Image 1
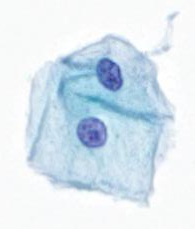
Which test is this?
Gynecologic cytology (Pap test).
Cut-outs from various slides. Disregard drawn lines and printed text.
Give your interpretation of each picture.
Read as intermediate squamous cell(s).
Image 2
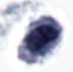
This shows high-grade squamous intraepithelial lesion (HSIL).
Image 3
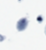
The finding here is Trichomonas vaginalis.
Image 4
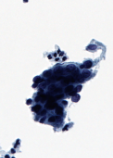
Atypical squamous cells, cannot exclude HSIL (ASC-H). Category: epithelial cell abnormality, squamous.
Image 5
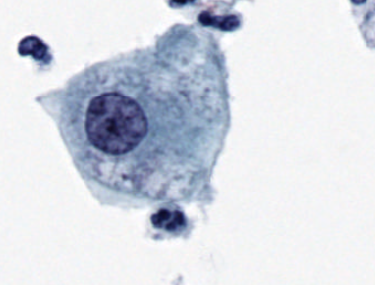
LSIL. Category: epithelial cell abnormality, squamous.
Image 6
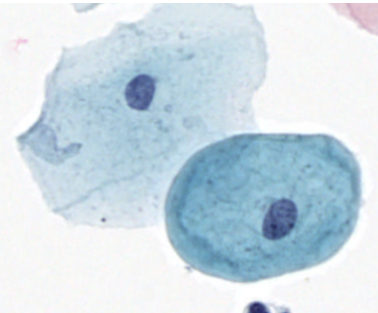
Intermediate squamous cell(s).